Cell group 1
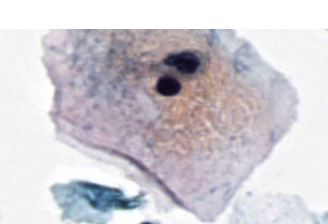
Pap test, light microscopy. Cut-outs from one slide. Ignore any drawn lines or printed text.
Superficial squamous cell(s). Category: normal cellular component.
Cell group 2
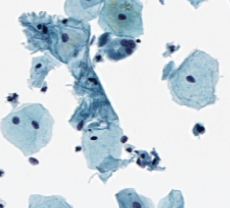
Intermediate squamous cell(s).
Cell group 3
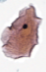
Seen here: superficial squamous cell(s) (category: normal cellular component).